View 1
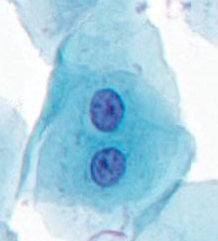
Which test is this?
Pap test, light microscopy.
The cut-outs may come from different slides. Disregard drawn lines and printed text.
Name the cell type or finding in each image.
ASC-US. Category: epithelial cell abnormality, squamous.
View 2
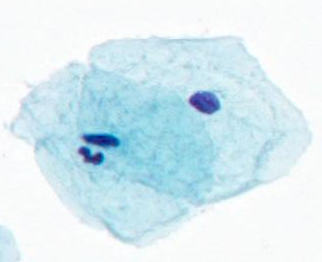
Seen here: intermediate squamous cell(s) (category: normal cellular component).
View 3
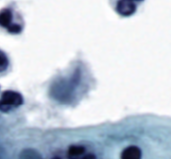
Seen here: Trichomonas vaginalis (category: organism).